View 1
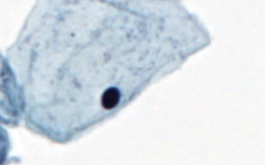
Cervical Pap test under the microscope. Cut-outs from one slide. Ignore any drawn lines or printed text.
Finding: superficial squamous cell(s)
Category: normal cellular component
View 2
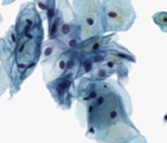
Finding: intermediate squamous cell(s)
Category: normal cellular component
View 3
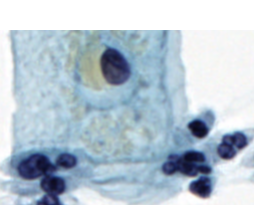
Finding: intermediate squamous cell(s)
Category: normal cellular component
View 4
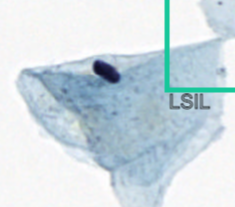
Finding: superficial squamous cell(s)
Category: normal cellular component
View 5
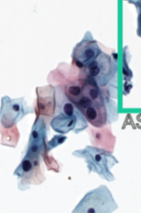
Finding: low-grade squamous intraepithelial lesion (LSIL)
Category: epithelial cell abnormality, squamous
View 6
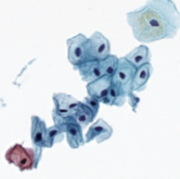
Finding: ASC-US
Category: epithelial cell abnormality, squamous